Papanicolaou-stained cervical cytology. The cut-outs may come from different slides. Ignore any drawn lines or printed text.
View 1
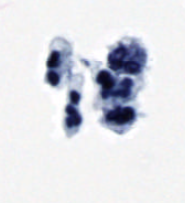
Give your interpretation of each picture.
The finding here is polymorphonuclear neutrophil(s).
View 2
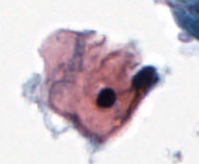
The finding here is superficial squamous cell(s).
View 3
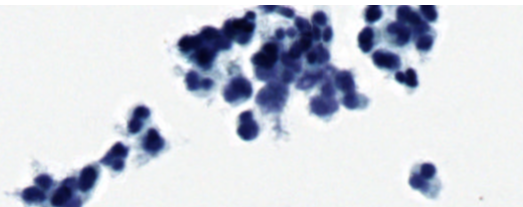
This shows polymorphonuclear neutrophil(s).
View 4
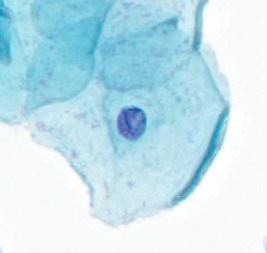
Interpretation: intermediate squamous cell(s).